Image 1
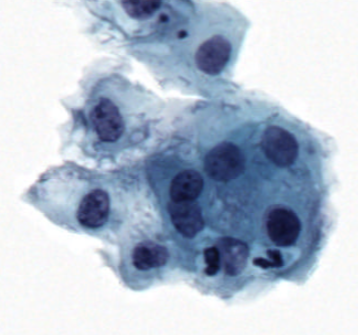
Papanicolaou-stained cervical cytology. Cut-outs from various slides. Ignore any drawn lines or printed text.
{"finding": "parabasal cell(s)", "category": "normal cellular component"}
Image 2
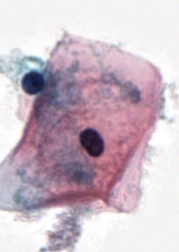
{"finding": "superficial squamous cell(s)", "category": "normal cellular component"}
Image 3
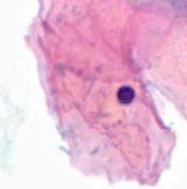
{"finding": "superficial squamous cell(s)", "category": "normal cellular component"}
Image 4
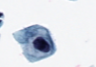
{"finding": "ASC-H", "category": "epithelial cell abnormality, squamous"}
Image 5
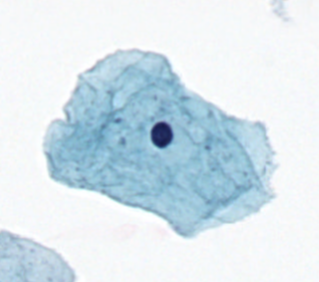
{"finding": "superficial squamous cell(s)", "category": "normal cellular component"}
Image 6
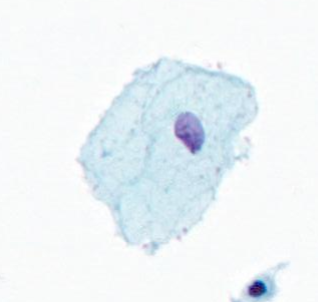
{"finding": "intermediate squamous cell(s)", "category": "normal cellular component"}
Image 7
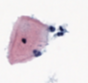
{"finding": "superficial squamous cell(s)", "category": "normal cellular component"}
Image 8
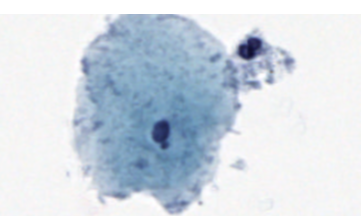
{"finding": "superficial squamous cell(s)", "category": "normal cellular component"}